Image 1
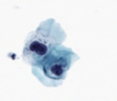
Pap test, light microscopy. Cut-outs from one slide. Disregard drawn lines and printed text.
This shows low-grade squamous intraepithelial lesion (LSIL).
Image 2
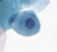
Parabasal cell(s).
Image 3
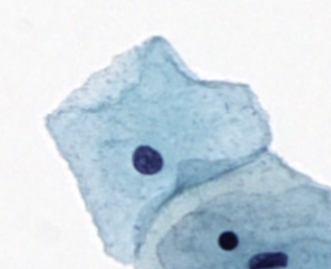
The finding here is intermediate squamous cell(s).
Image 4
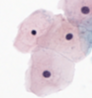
Superficial squamous cell(s). Category: normal cellular component.
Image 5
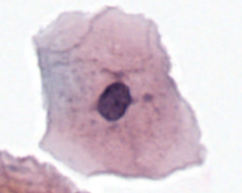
Read as superficial squamous cell(s).
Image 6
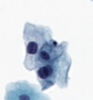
Low-grade squamous intraepithelial lesion (LSIL).